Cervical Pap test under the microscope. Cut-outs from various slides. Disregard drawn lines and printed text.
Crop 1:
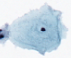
Finding: superficial squamous cell(s)
Category: normal cellular component
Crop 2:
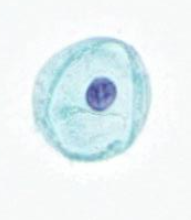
Finding: squamous cell(s) with a perinuclear halo
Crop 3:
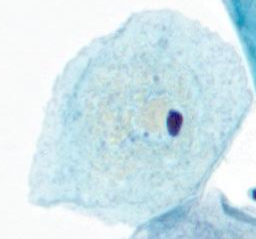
Finding: superficial squamous cell(s)
Category: normal cellular component